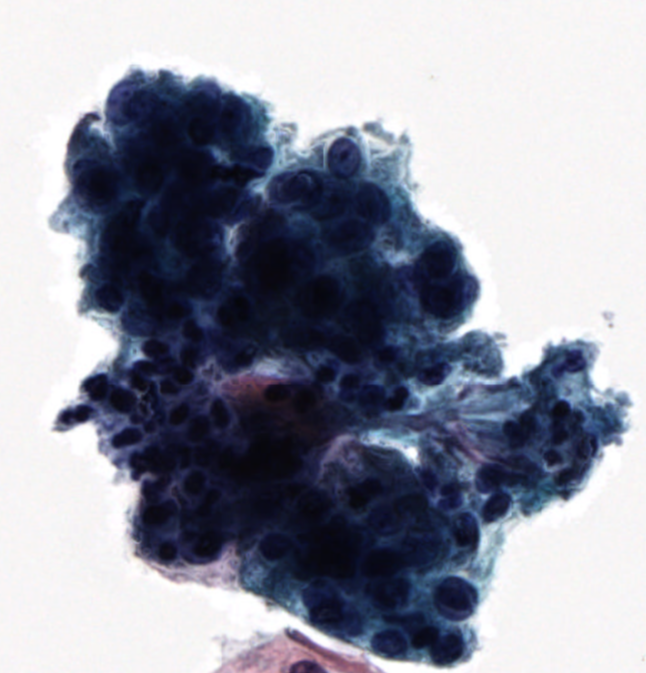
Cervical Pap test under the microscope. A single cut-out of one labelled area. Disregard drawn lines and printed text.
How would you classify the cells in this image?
The finding here is endocervical cell(s).